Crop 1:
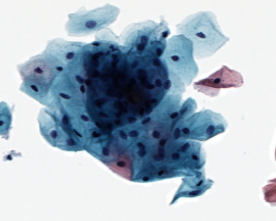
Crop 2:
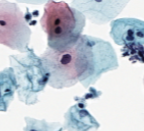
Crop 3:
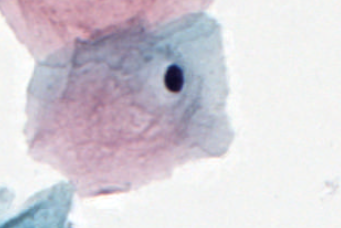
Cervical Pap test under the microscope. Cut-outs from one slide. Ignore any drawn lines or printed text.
{"crop_1": "intermediate squamous cell(s)", "crop_2": "squamous cell(s) with repair", "crop_3": "superficial squamous cell(s)"}